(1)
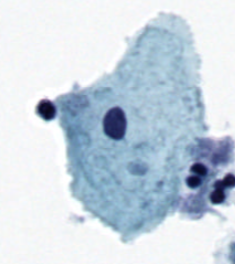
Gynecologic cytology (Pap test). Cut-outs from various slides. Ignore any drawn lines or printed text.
{"finding": "intermediate squamous cell(s)", "category": "normal cellular component"}
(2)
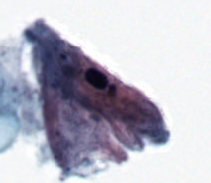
{"finding": "superficial squamous cell(s)", "category": "normal cellular component"}
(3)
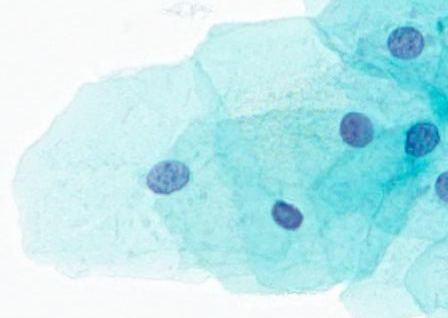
{"finding": "intermediate squamous cell(s)", "category": "normal cellular component"}
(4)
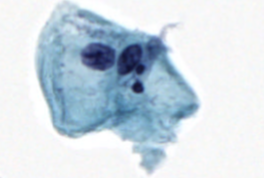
{"finding": "intermediate squamous cell(s)", "category": "normal cellular component"}
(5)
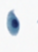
{"finding": "squamous metaplasia", "category": "non-neoplastic finding"}
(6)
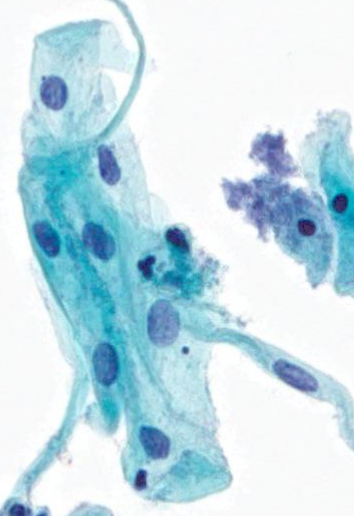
{"finding": "intermediate squamous cell(s)", "category": "normal cellular component"}